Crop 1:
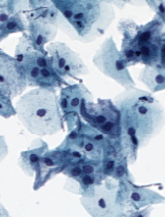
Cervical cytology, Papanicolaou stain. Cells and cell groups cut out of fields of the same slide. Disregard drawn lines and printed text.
Finding: fungal organisms morphologically consistent with Candida spp.
Category: organism
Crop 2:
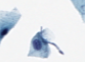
Finding: fungal organisms morphologically consistent with Candida spp.
Category: organism
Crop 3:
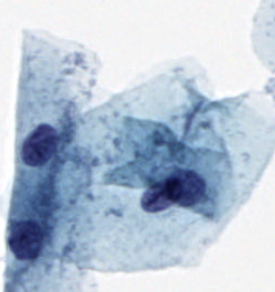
Finding: intermediate squamous cell(s)
Category: normal cellular component
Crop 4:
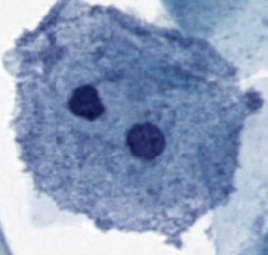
Finding: shift in flora suggestive of bacterial vaginosis
Category: organism
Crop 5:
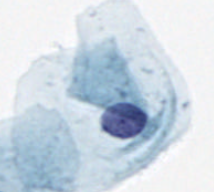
Finding: intermediate squamous cell(s)
Category: normal cellular component
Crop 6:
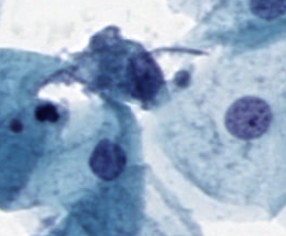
Finding: fungal organisms morphologically consistent with Candida spp.
Category: organism